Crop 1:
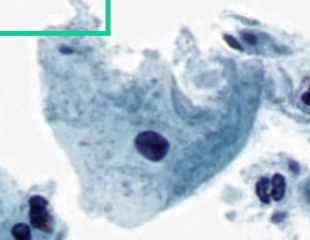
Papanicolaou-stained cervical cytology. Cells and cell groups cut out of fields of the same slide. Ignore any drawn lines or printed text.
The finding here is intermediate squamous cell(s).
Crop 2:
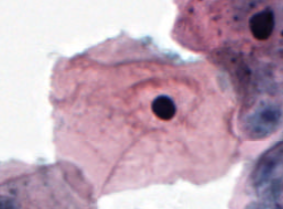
Seen here: shift in flora suggestive of bacterial vaginosis (category: organism).
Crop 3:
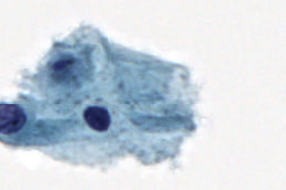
Intermediate squamous cell(s).
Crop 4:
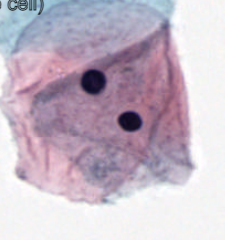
Seen here: shift in flora suggestive of bacterial vaginosis (category: organism).
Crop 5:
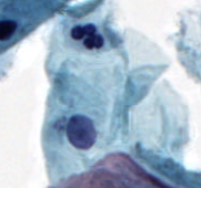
This shows intermediate squamous cell(s).
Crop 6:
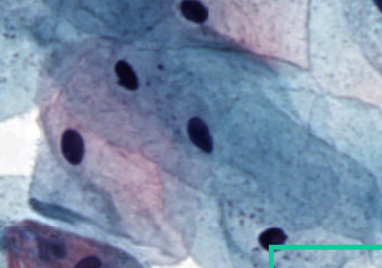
Intermediate squamous cell(s).